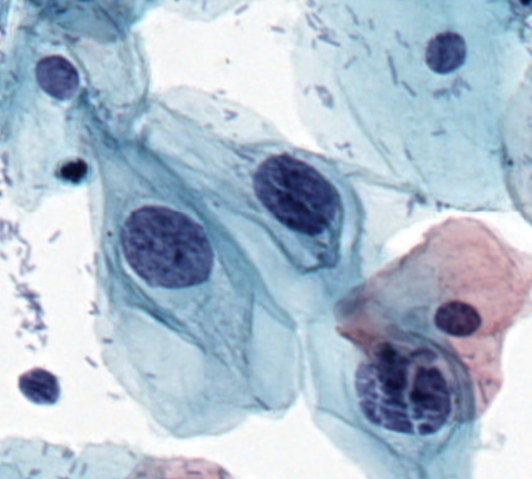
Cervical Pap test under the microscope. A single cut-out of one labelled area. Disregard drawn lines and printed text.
Seen here: low-grade squamous intraepithelial lesion (LSIL) (category: epithelial cell abnormality, squamous).